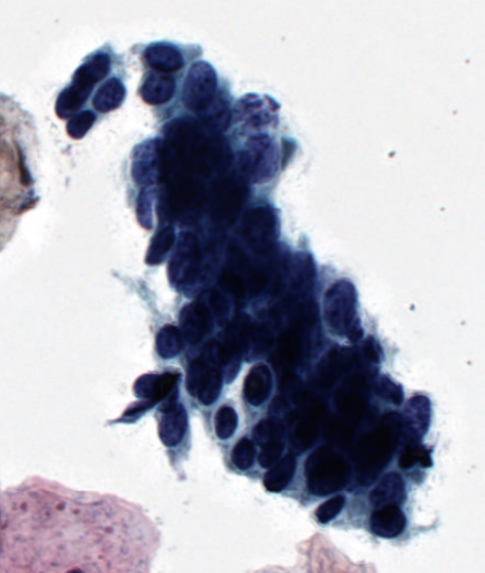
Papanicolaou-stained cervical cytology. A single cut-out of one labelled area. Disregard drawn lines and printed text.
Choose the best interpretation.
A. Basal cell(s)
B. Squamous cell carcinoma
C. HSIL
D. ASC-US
C. HSIL